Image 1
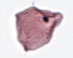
Cervical Pap test under the microscope.
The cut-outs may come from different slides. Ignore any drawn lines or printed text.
Finding: superficial squamous cell(s)
Category: normal cellular component
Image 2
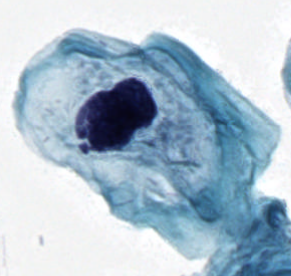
Finding: low-grade squamous intraepithelial lesion (LSIL)
Category: epithelial cell abnormality, squamous
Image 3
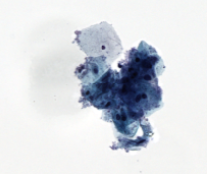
Finding: Gardnerella vaginalis
Category: organism
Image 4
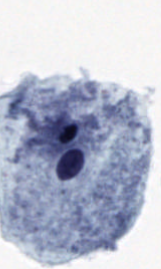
Finding: Gardnerella vaginalis
Category: organism
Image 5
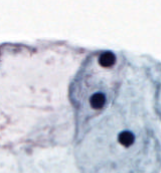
Finding: superficial squamous cell(s)
Category: normal cellular component